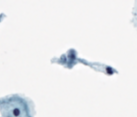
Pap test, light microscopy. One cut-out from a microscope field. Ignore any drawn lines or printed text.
Interpretation: Trichomonas vaginalis.